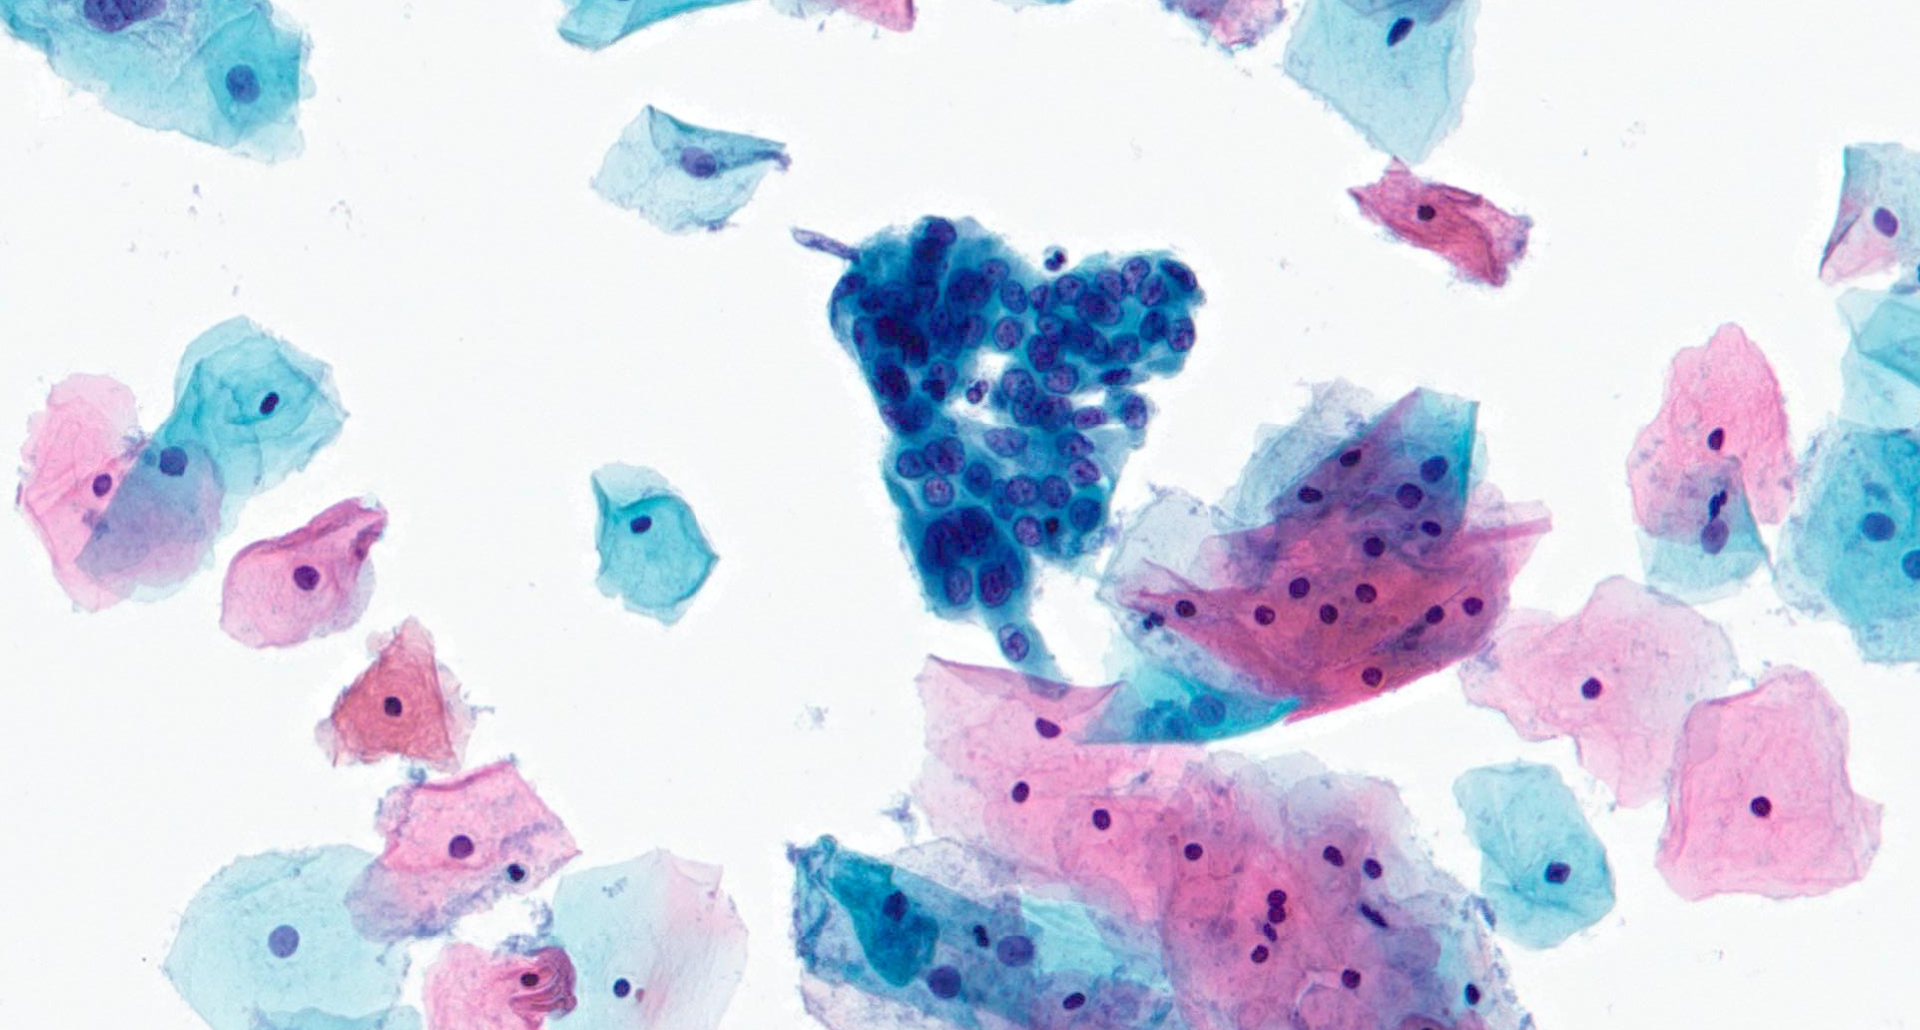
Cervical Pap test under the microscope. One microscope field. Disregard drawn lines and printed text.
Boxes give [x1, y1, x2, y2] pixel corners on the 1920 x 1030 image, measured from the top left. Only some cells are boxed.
1. Superficial squamous cell(s): [9, 291, 392, 651]
2. Superficial squamous cell(s): [320, 751, 571, 945]
3. Intermediate squamous cell(s): [562, 90, 787, 252]
4. Endocervical cell(s): [789, 184, 1223, 701]
5. Superficial squamous cell(s): [1324, 133, 1563, 309]
6. Intermediate squamous cell(s): [1446, 749, 1642, 974]
7. Intermediate squamous cell(s): [1624, 439, 1784, 642]
8. Superficial squamous cell(s): [1658, 672, 1893, 915]